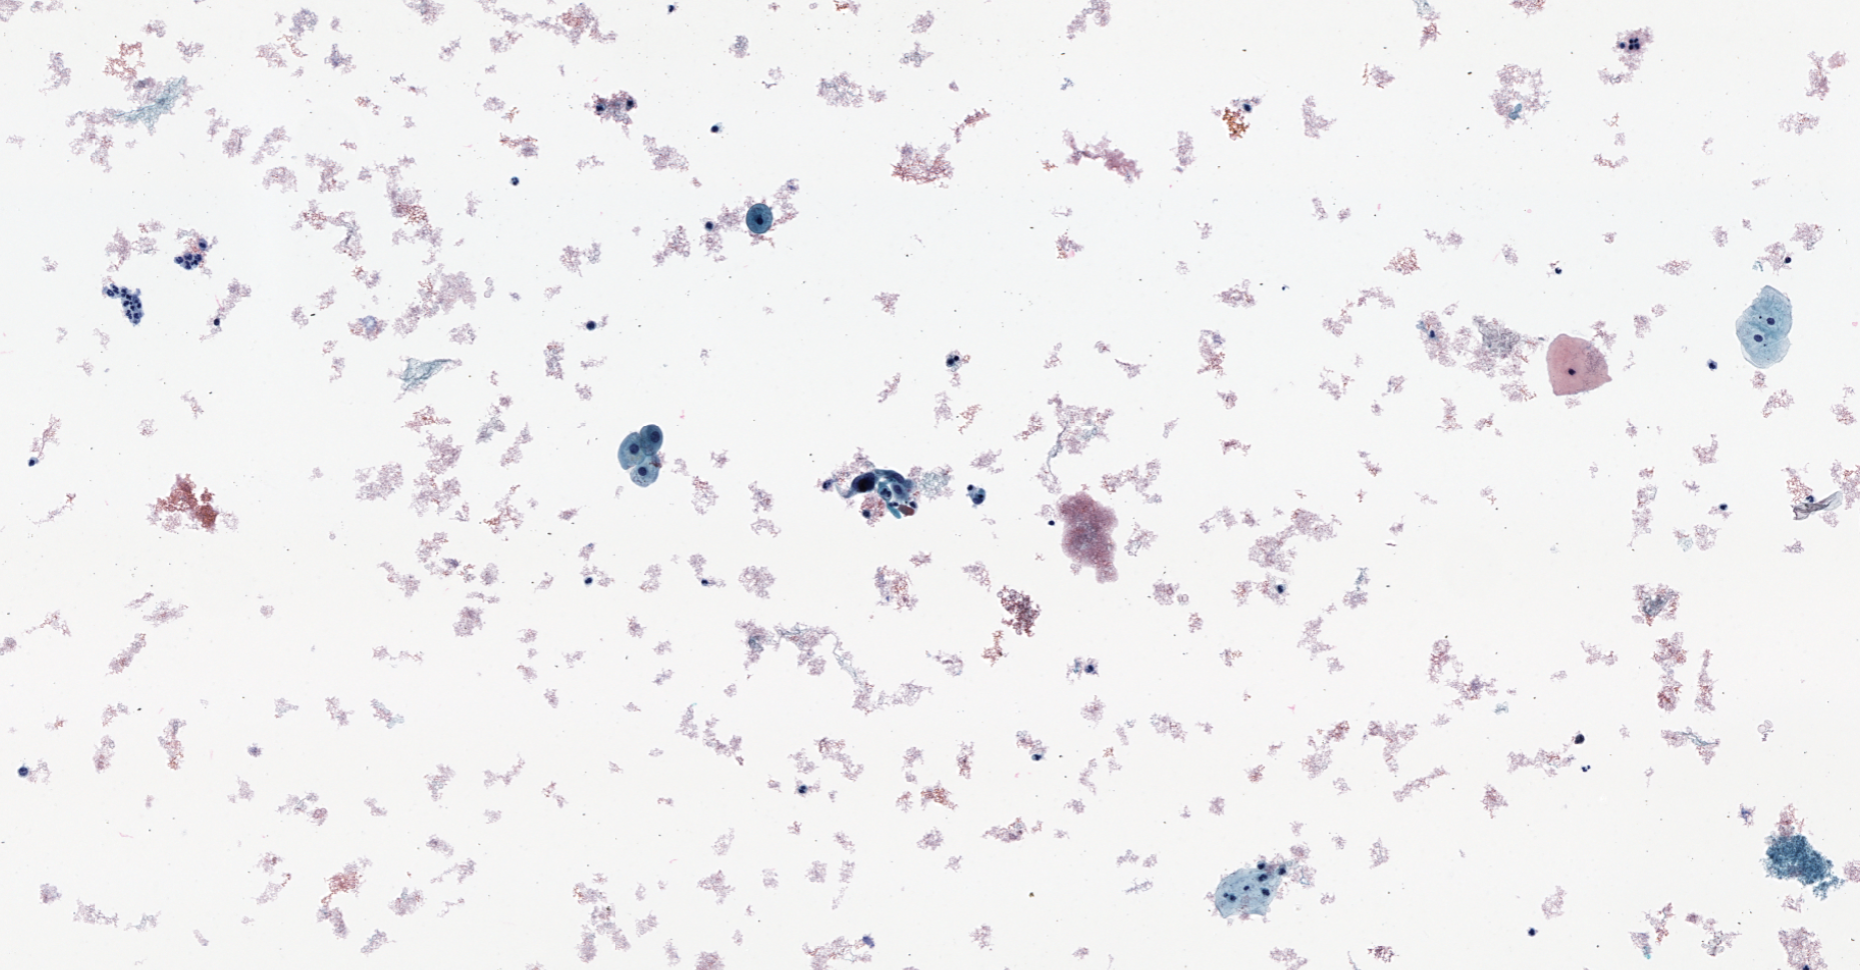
Gynecologic cytology (Pap test).
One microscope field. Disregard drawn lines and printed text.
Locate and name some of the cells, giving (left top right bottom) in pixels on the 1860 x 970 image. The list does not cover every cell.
- (565 302 632 352): polymorphonuclear neutrophil(s)
- (1033 502 1082 552): polymorphonuclear neutrophil(s)